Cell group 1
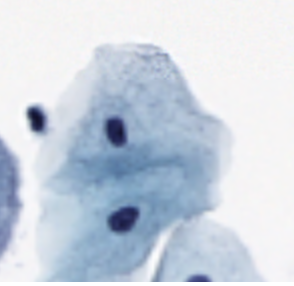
Cervical cytology, Papanicolaou stain.
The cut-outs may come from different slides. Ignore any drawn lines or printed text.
This shows superficial squamous cell(s).
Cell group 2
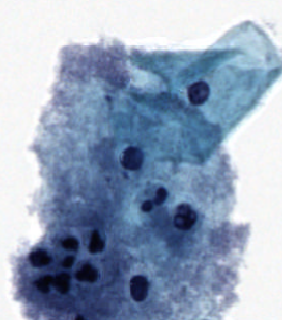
Seen here: Gardnerella vaginalis (category: organism).
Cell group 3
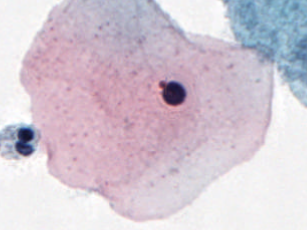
Seen here: superficial squamous cell(s) (category: normal cellular component).
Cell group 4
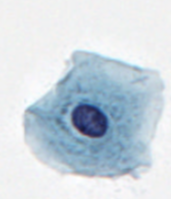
This shows intermediate squamous cell(s).
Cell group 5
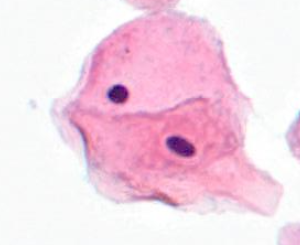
Read as superficial squamous cell(s).